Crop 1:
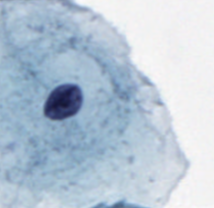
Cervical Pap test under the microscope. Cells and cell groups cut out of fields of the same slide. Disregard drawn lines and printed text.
{"finding": "intermediate squamous cell(s)", "category": "normal cellular component"}
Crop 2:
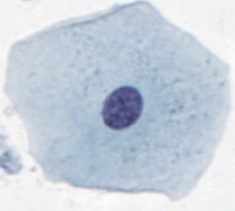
{"finding": "intermediate squamous cell(s)", "category": "normal cellular component"}
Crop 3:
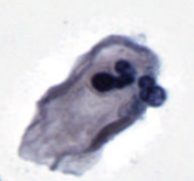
{"finding": "superficial squamous cell(s)", "category": "normal cellular component"}
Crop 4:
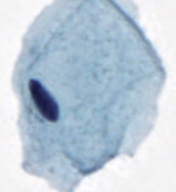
{"finding": "superficial squamous cell(s)", "category": "normal cellular component"}